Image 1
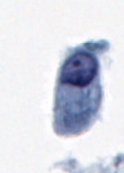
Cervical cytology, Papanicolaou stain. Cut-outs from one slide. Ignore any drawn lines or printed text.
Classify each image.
Endocervical glandular cell(s).
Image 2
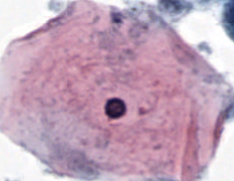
The finding here is superficial squamous cell(s).
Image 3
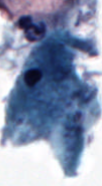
Interpretation: intermediate squamous cell(s).
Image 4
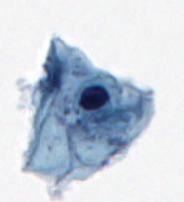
The finding here is intermediate squamous cell(s).
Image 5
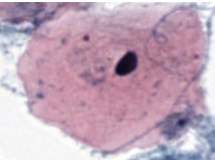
This shows superficial squamous cell(s).